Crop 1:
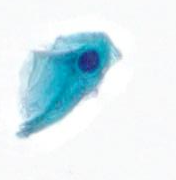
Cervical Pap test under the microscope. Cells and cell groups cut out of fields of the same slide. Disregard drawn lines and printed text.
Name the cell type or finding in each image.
The finding here is superficial squamous cell(s).
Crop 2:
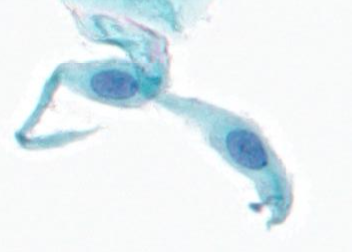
This shows squamous metaplasia.
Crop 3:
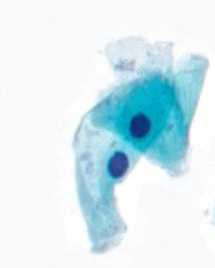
The finding here is intermediate squamous cell(s).
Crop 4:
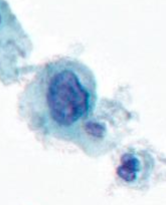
ASC-H. Category: epithelial cell abnormality, squamous.